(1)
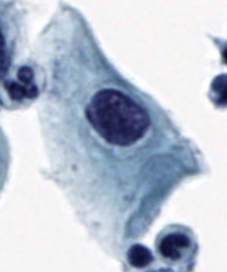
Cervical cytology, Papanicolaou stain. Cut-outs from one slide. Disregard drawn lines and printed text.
{"finding": "squamous cell(s) with repair", "category": "non-neoplastic finding"}
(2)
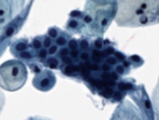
{"finding": "endocervical cell(s)", "category": "normal cellular component"}
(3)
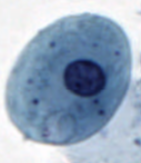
{"finding": "parabasal cell(s)", "category": "normal cellular component"}
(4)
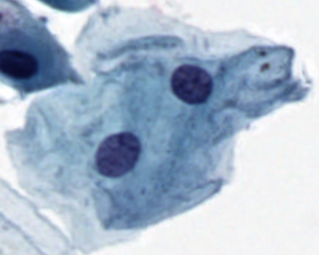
{"finding": "intermediate squamous cell(s)", "category": "normal cellular component"}
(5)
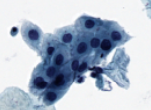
{"finding": "squamous metaplasia", "category": "non-neoplastic finding"}